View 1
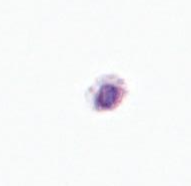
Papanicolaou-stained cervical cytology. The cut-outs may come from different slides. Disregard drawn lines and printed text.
{"finding": "histiocyte(s)"}
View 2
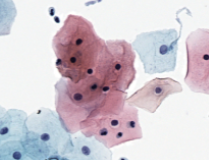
{"finding": "superficial squamous cell(s)", "category": "normal cellular component"}